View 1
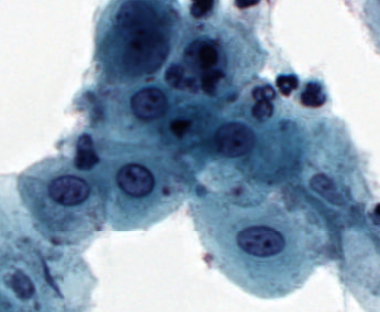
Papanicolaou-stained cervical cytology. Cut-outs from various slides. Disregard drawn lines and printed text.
Parabasal cell(s).
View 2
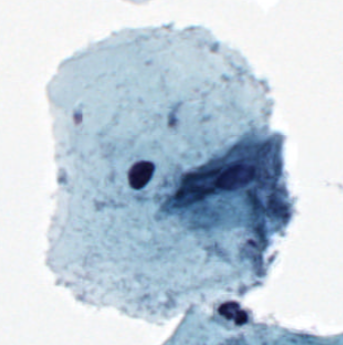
Read as superficial squamous cell(s).
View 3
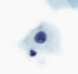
Seen here: intermediate squamous cell(s) (category: normal cellular component).
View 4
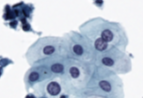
Squamous metaplasia. Category: non-neoplastic finding.
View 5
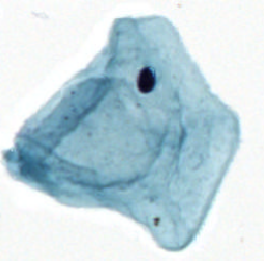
Superficial squamous cell(s). Category: normal cellular component.
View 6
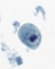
The finding here is parabasal cell(s).
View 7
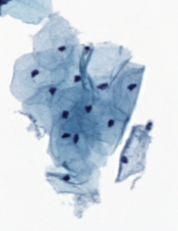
Superficial squamous cell(s). Category: normal cellular component.
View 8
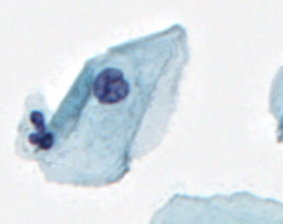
Intermediate squamous cell(s).